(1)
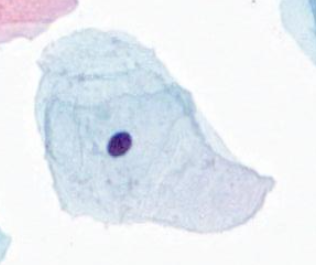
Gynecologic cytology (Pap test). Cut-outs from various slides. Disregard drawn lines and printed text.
Finding: superficial squamous cell(s)
Category: normal cellular component
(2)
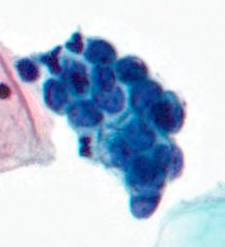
Finding: endocervical glandular cell(s)
Category: normal cellular component